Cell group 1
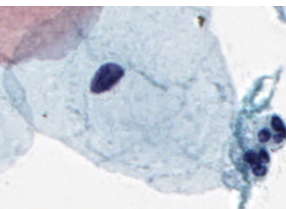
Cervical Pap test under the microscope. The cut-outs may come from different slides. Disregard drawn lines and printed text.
{"finding": "intermediate squamous cell(s)", "category": "normal cellular component"}
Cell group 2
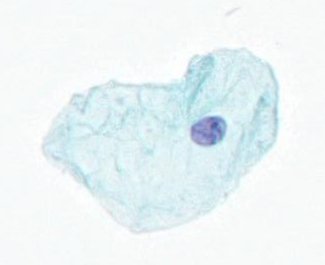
{"finding": "intermediate squamous cell(s)", "category": "normal cellular component"}